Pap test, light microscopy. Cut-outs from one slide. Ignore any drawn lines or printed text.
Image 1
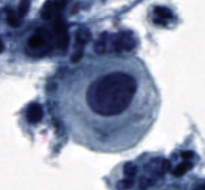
Parabasal cell(s). Category: normal cellular component.
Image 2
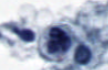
Interpretation: polymorphonuclear neutrophil(s).
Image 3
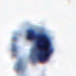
Interpretation: polymorphonuclear neutrophil(s).